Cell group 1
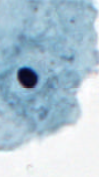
Cervical Pap test under the microscope.
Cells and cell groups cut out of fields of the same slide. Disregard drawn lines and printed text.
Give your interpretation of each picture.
Superficial squamous cell(s). Category: normal cellular component.
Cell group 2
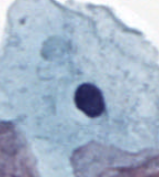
The finding here is intermediate squamous cell(s).
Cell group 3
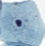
Intermediate squamous cell(s).
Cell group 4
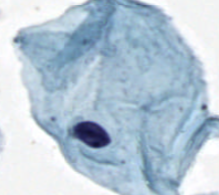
Interpretation: intermediate squamous cell(s).
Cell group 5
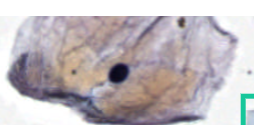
The finding here is superficial squamous cell(s).